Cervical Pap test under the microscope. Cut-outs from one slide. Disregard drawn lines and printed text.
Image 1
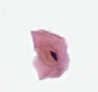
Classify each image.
The finding here is superficial squamous cell(s).
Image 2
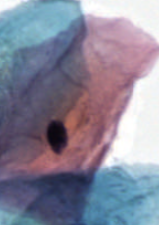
Read as superficial squamous cell(s).
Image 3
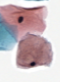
Seen here: superficial squamous cell(s) (category: normal cellular component).
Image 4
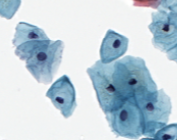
Intermediate squamous cell(s).